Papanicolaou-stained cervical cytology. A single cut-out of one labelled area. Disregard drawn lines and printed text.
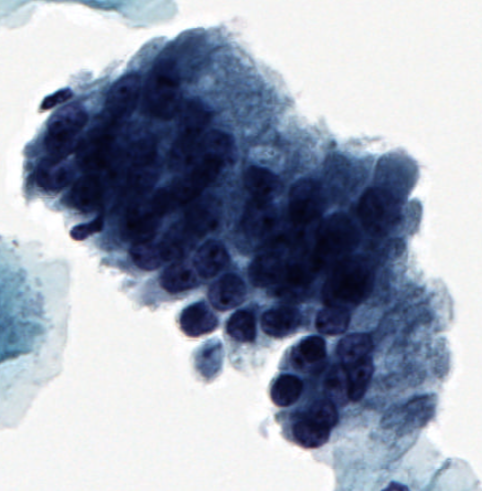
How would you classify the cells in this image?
Endocervical glandular cell(s).